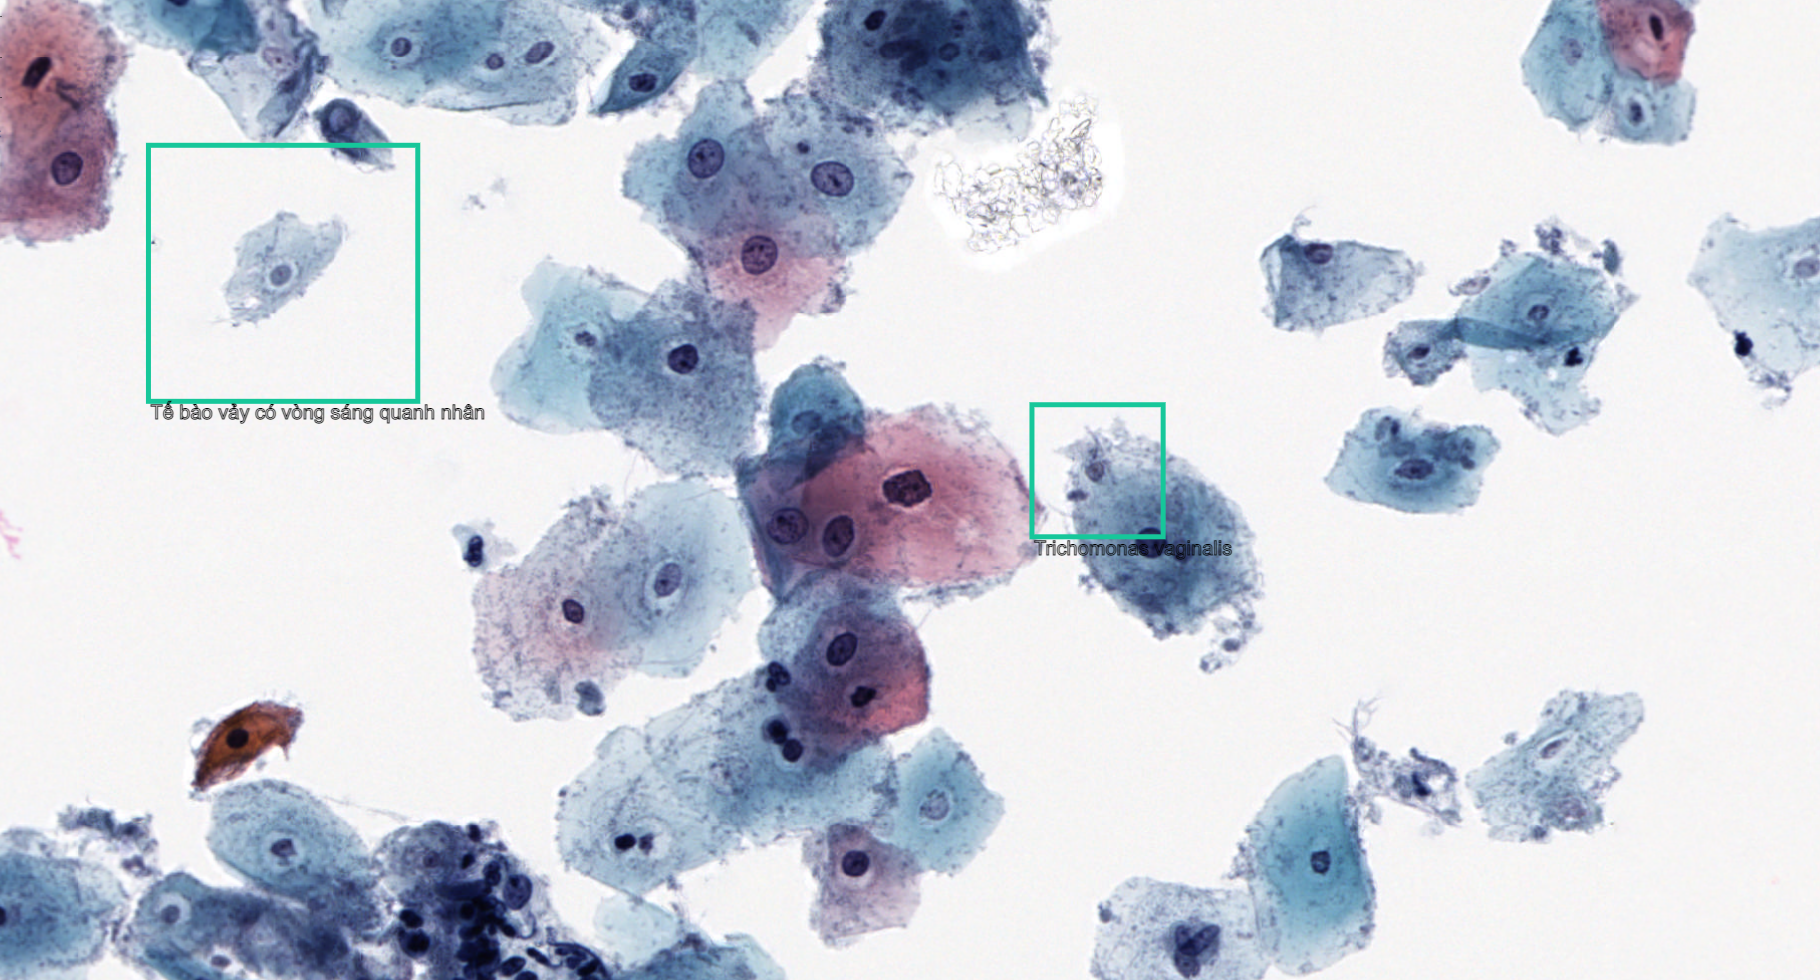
Papanicolaou-stained cervical cytology.
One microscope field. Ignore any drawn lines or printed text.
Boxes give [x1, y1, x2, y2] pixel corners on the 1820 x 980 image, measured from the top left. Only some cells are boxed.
- [148, 145, 418, 401]: squamous cell(s) with a perinuclear halo
- [529, 451, 802, 708]: squamous cell(s) with a perinuclear halo
- [1032, 405, 1163, 537]: Trichomonas vaginalis
- [1409, 230, 1527, 345]: Trichomonas vaginalis
- [1522, 17, 1764, 230]: squamous cell(s) with a perinuclear halo